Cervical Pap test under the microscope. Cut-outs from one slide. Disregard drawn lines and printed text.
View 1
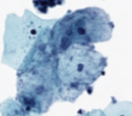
Interpretation: Gardnerella vaginalis.
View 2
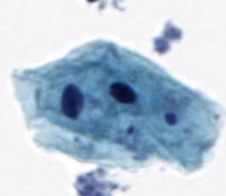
Read as superficial squamous cell(s).